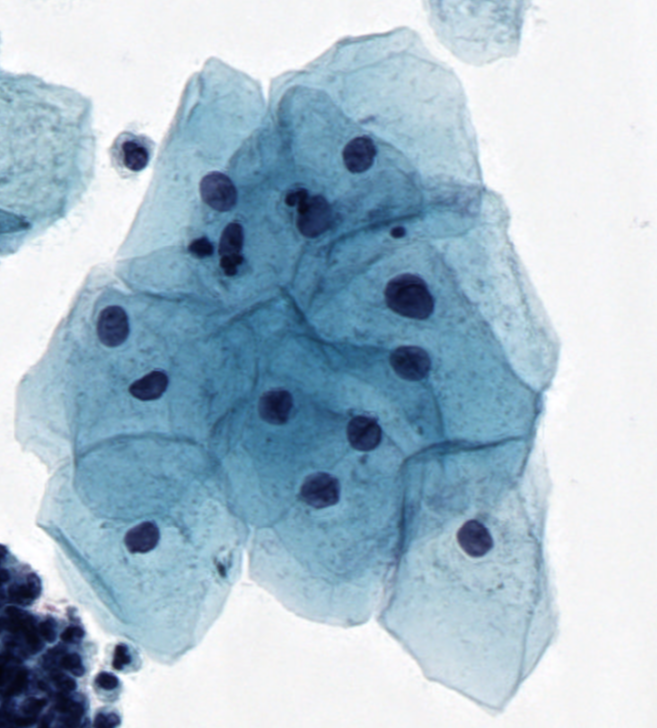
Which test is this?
Gynecologic cytology (Pap test).
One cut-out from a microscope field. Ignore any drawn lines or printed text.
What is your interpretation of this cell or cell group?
Read as intermediate squamous cell(s).